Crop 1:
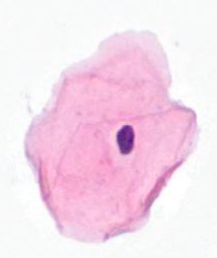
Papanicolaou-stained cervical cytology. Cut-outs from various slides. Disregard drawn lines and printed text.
Finding: superficial squamous cell(s)
Category: normal cellular component
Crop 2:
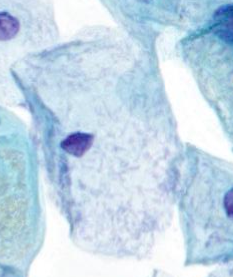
Finding: atypical squamous cells of undetermined significance (ASC-US)
Category: epithelial cell abnormality, squamous
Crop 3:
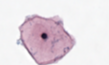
Finding: superficial squamous cell(s)
Category: normal cellular component
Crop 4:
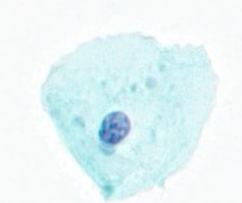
Finding: intermediate squamous cell(s)
Category: normal cellular component